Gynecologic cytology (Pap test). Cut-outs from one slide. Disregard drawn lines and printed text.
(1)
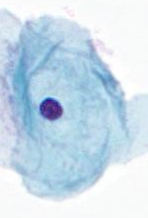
Interpretation: superficial squamous cell(s).
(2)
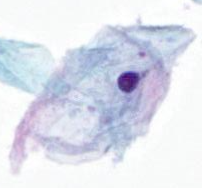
This shows superficial squamous cell(s).